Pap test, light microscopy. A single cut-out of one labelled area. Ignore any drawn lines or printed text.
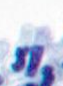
Finding: endocervical cell(s)
Category: normal cellular component